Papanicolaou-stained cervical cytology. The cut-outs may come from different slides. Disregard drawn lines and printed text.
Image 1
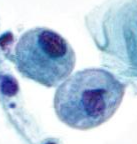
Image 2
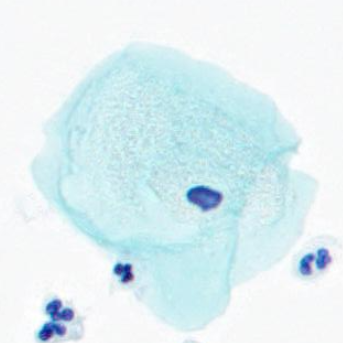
Image 1: histiocyte(s)
Image 2: superficial squamous cell(s)